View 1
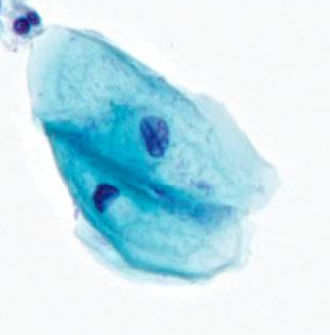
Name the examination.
Papanicolaou-stained cervical cytology.
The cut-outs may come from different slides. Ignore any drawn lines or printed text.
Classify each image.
Intermediate squamous cell(s). Category: normal cellular component.
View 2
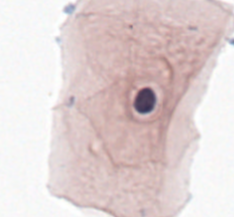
Superficial squamous cell(s). Category: normal cellular component.
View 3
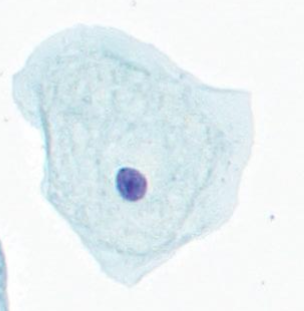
Read as intermediate squamous cell(s).